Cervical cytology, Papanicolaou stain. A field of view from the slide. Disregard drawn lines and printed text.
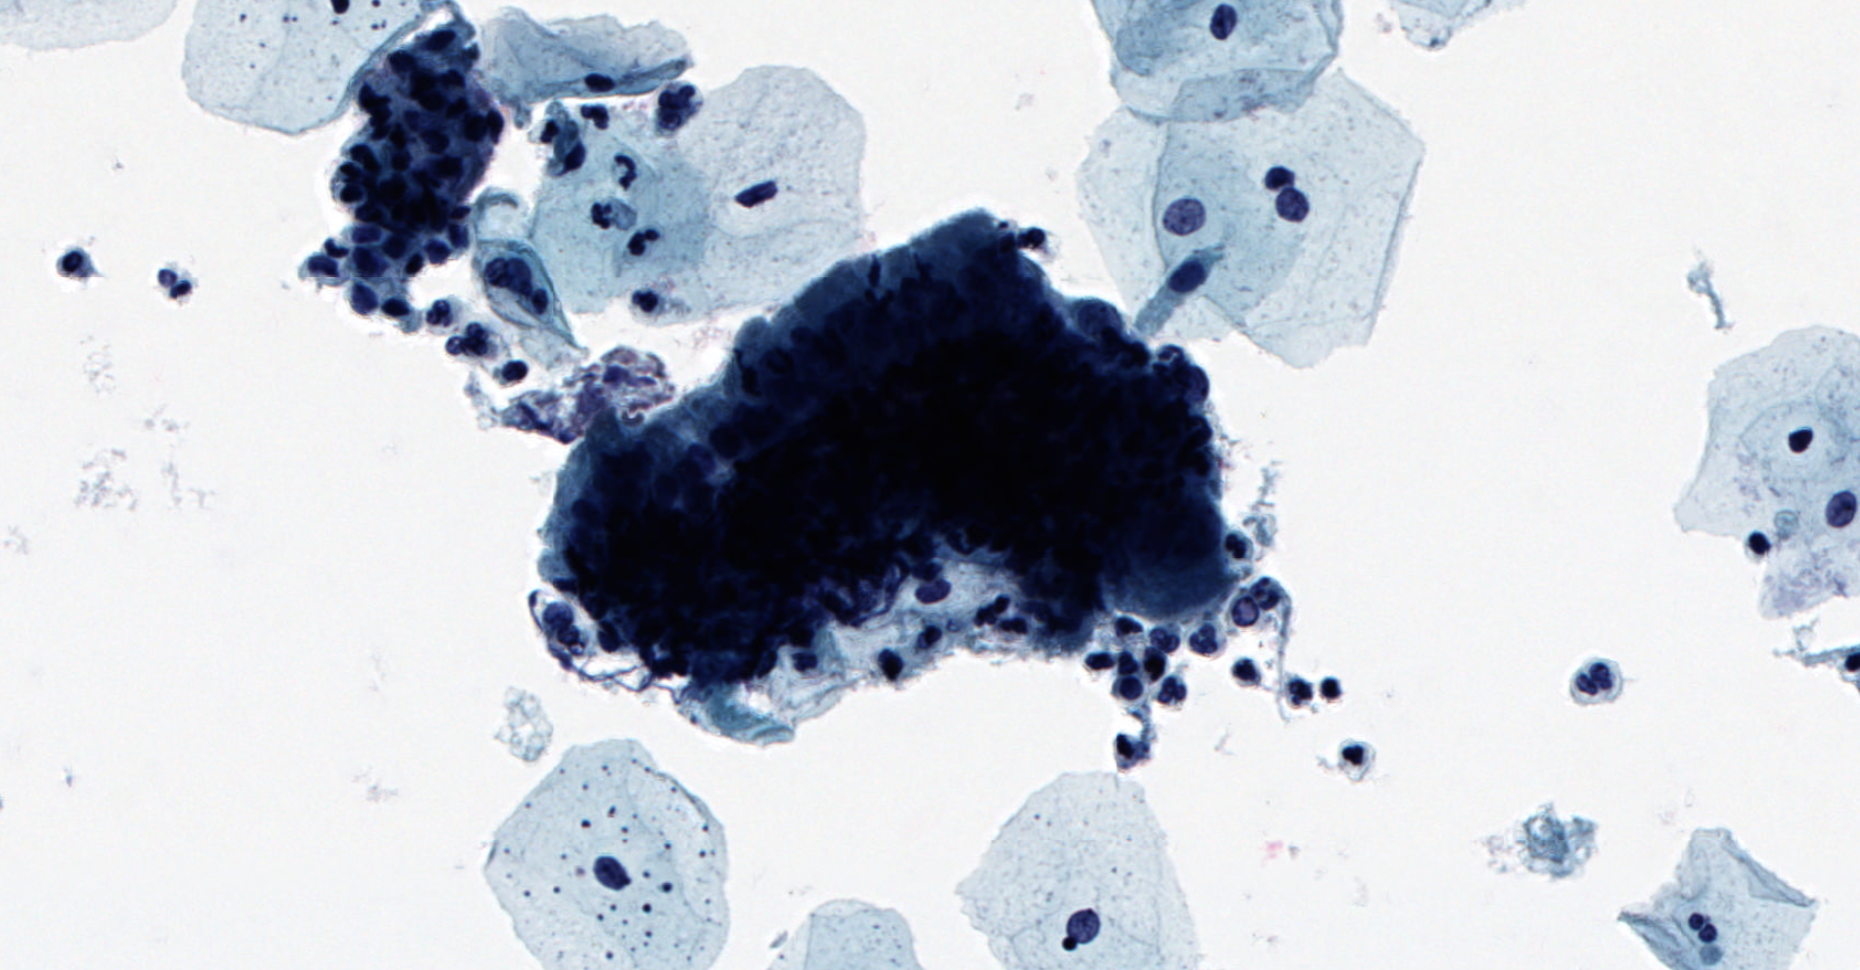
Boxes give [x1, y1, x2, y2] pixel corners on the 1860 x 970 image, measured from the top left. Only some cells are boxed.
1. Neutrophil(s): [140, 265, 225, 331]
2. Endocervical cell(s): [301, 16, 509, 313]
3. Intermediate squamous cell(s): [463, 742, 793, 970]
4. Endometrial cells: [511, 230, 1274, 714]
5. Intermediate squamous cell(s): [959, 775, 1257, 967]
6. Intermediate squamous cell(s): [1058, 0, 1499, 224]
7. Neutrophil(s): [1285, 672, 1410, 820]
8. Neutrophil(s): [1554, 637, 1652, 722]
9. Intermediate squamous cell(s): [1687, 285, 1860, 668]